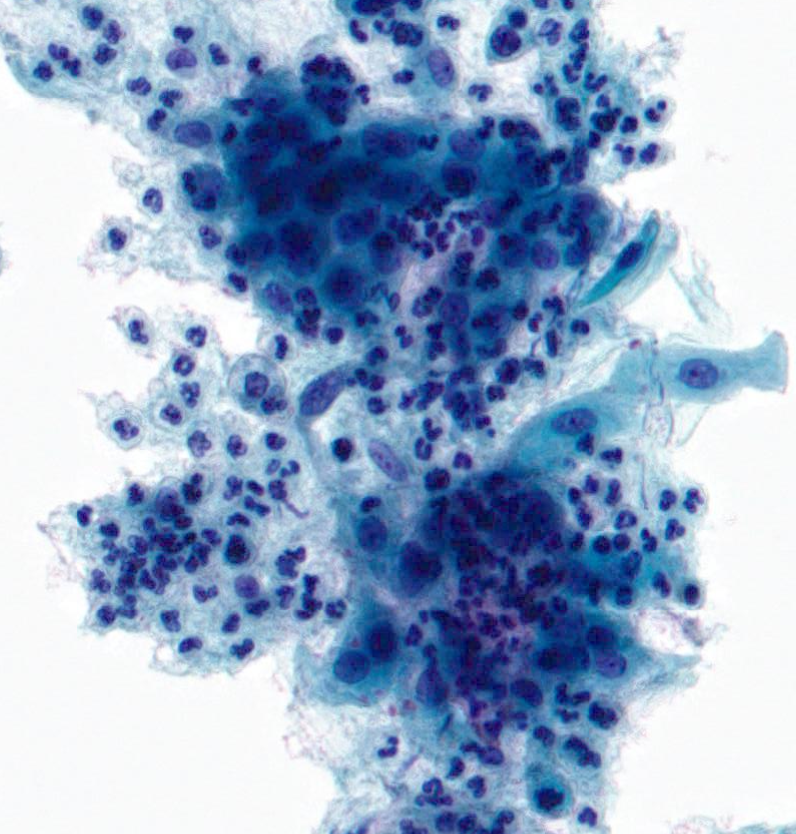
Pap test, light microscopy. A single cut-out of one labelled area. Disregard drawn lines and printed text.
Finding: ASC-H
Category: epithelial cell abnormality, squamous